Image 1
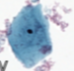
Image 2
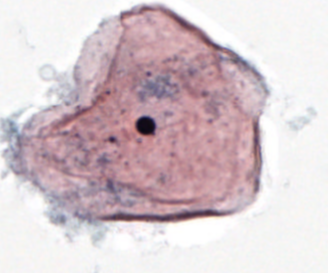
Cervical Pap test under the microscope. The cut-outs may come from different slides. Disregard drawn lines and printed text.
Image 1: superficial squamous cell(s)
Image 2: superficial squamous cell(s)